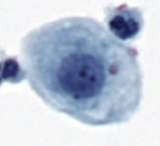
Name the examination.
Pap test, light microscopy.
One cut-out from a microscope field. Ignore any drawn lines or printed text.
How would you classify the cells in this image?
Intermediate squamous cell(s).